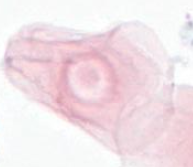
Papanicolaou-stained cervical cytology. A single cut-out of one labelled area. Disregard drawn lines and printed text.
Interpretation: keratotic change.